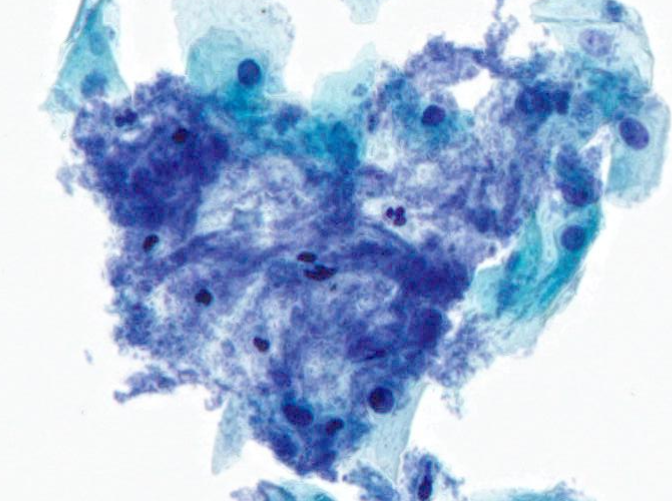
Pap test, light microscopy.
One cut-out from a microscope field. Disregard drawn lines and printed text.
This shows Gardnerella vaginalis.